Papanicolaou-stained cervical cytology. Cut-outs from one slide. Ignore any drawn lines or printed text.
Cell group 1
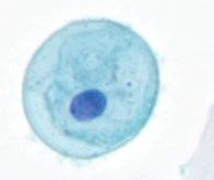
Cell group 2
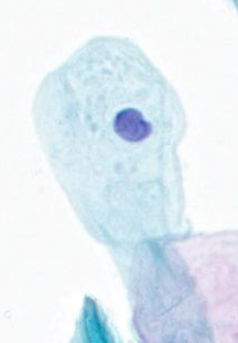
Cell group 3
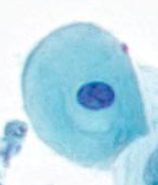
Cell group 1: parabasal cell(s)
Cell group 2: intermediate squamous cell(s)
Cell group 3: intermediate squamous cell(s)